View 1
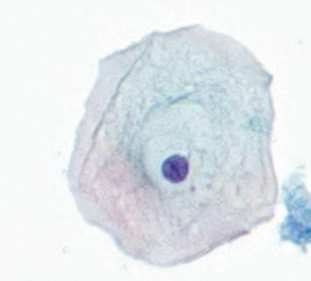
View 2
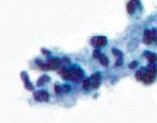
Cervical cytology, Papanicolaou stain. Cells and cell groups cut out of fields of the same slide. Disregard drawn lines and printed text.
View 1: superficial squamous cell(s)
View 2: neutrophil(s)